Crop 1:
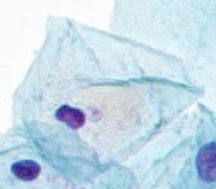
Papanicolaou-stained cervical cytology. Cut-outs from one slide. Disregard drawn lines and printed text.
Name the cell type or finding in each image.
Seen here: superficial squamous cell(s) (category: normal cellular component).
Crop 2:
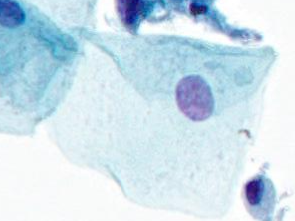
Read as intermediate squamous cell(s).
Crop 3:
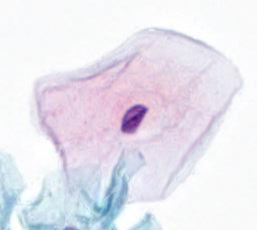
Superficial squamous cell(s). Category: normal cellular component.
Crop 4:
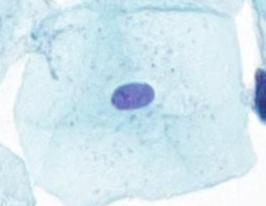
Intermediate squamous cell(s). Category: normal cellular component.
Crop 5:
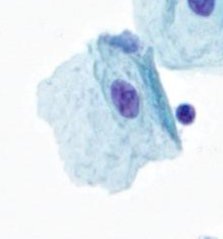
Intermediate squamous cell(s). Category: normal cellular component.